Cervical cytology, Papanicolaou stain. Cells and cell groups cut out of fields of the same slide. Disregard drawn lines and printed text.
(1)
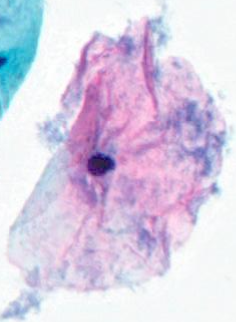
Finding: superficial squamous cell(s)
Category: normal cellular component
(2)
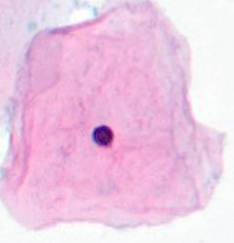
Finding: superficial squamous cell(s)
Category: normal cellular component
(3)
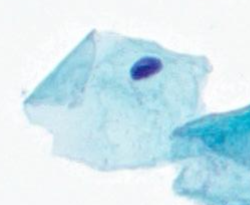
Finding: superficial squamous cell(s)
Category: normal cellular component
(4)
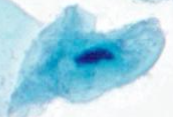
Finding: superficial squamous cell(s)
Category: normal cellular component